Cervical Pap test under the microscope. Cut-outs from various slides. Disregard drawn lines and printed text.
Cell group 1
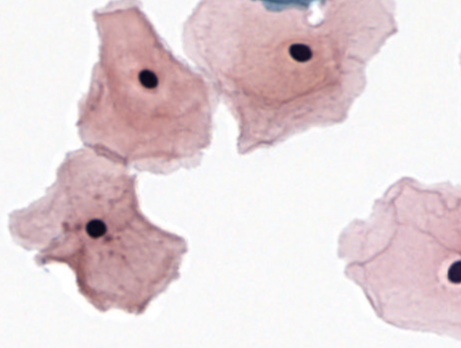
Finding: superficial squamous cell(s)
Category: normal cellular component
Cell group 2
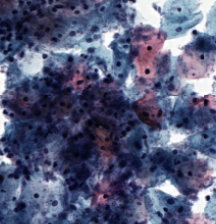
Finding: Gardnerella vaginalis (shift in flora suggestive of bacterial vaginosis)
Category: organism